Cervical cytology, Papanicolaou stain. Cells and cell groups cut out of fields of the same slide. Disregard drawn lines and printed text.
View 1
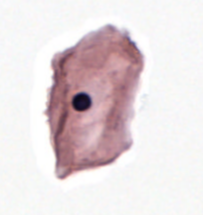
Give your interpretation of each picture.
Superficial squamous cell(s). Category: normal cellular component.
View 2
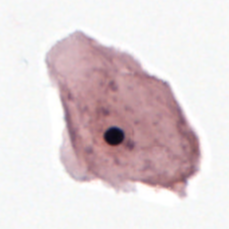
The finding here is superficial squamous cell(s).
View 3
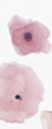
Read as superficial squamous cell(s).
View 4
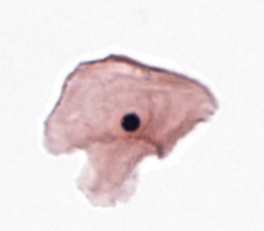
Seen here: superficial squamous cell(s) (category: normal cellular component).
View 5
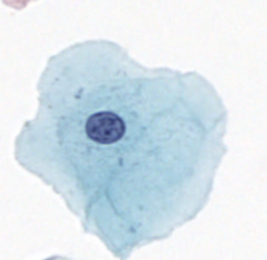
Seen here: intermediate squamous cell(s) (category: normal cellular component).